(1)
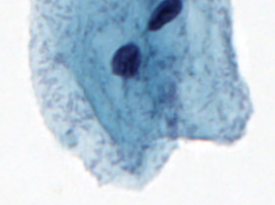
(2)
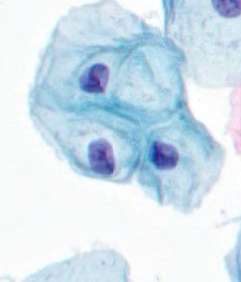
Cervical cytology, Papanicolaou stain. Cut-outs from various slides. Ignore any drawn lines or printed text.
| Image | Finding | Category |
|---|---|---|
| 1 | intermediate squamous cell(s) | normal cellular component |
| 2 | intermediate squamous cell(s) | normal cellular component |